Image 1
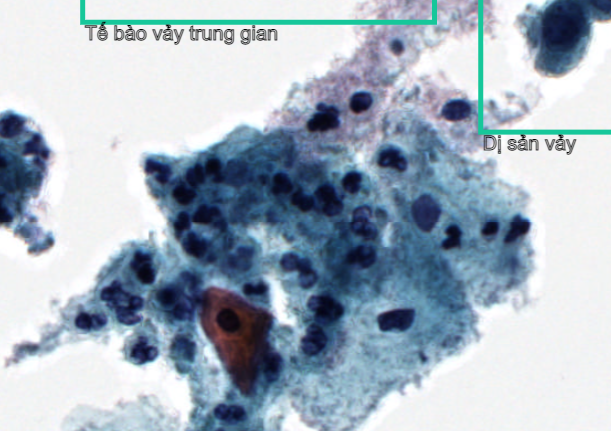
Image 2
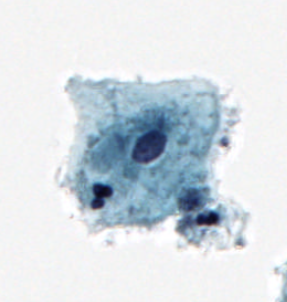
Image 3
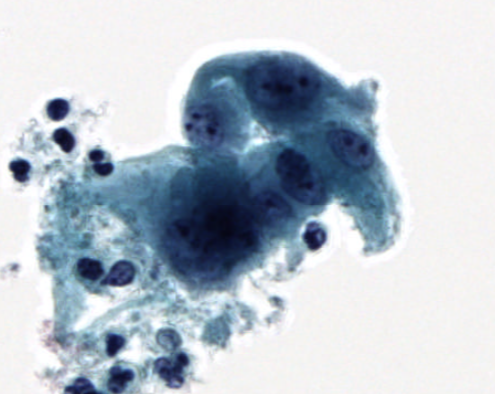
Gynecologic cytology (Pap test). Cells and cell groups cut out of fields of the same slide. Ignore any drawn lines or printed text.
Image 1: polymorphonuclear neutrophil(s)
Image 2: intermediate squamous cell(s)
Image 3: squamous metaplasia